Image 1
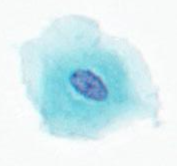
Pap test, light microscopy.
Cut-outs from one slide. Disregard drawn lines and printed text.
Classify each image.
Intermediate squamous cell(s).
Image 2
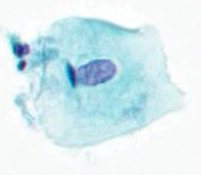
Intermediate squamous cell(s).
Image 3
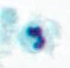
Interpretation: polymorphonuclear neutrophil(s).
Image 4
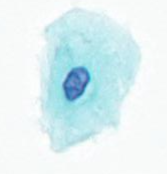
The finding here is intermediate squamous cell(s).